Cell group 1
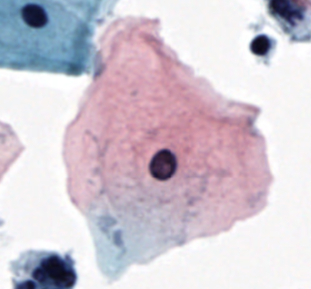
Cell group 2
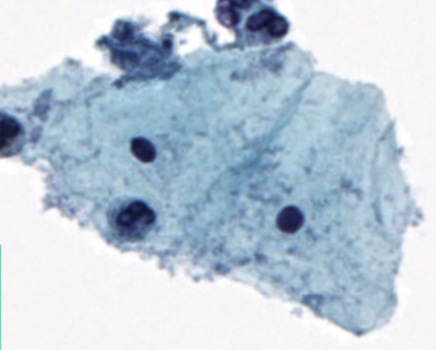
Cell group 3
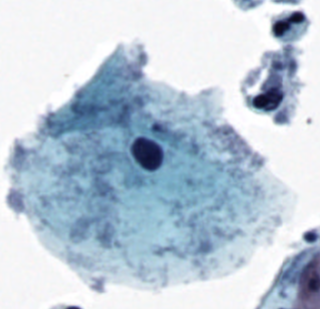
Pap test, light microscopy.
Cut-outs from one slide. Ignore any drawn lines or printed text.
Cell group 1: superficial squamous cell(s)
Cell group 2: superficial squamous cell(s)
Cell group 3: shift in flora suggestive of bacterial vaginosis